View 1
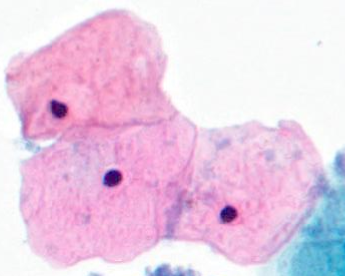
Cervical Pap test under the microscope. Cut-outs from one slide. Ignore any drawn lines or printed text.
Finding: superficial squamous cell(s)
Category: normal cellular component
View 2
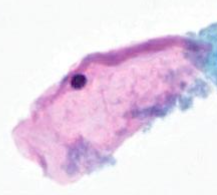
Finding: superficial squamous cell(s)
Category: normal cellular component
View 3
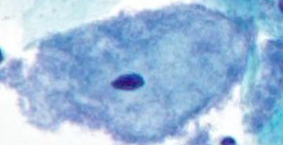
Finding: Gardnerella vaginalis
Category: organism
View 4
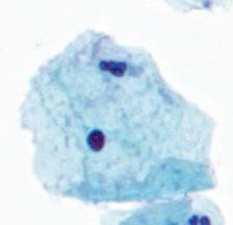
Finding: superficial squamous cell(s)
Category: normal cellular component
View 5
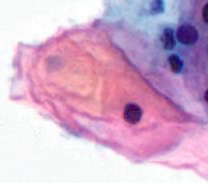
Finding: superficial squamous cell(s)
Category: normal cellular component
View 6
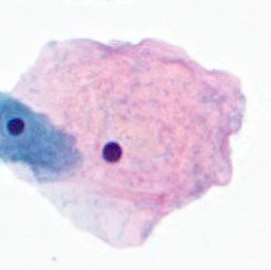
Finding: superficial squamous cell(s)
Category: normal cellular component
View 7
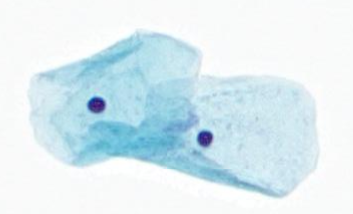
Finding: superficial squamous cell(s)
Category: normal cellular component
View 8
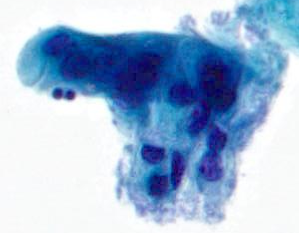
Finding: squamous metaplasia
Category: non-neoplastic finding